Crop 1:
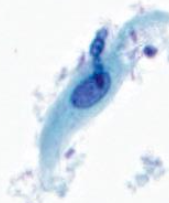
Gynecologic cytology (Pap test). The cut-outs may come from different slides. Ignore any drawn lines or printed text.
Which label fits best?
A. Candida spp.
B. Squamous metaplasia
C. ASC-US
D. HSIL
B. Squamous metaplasia
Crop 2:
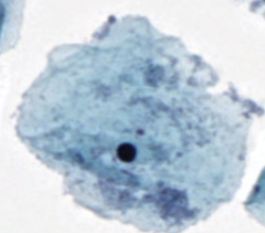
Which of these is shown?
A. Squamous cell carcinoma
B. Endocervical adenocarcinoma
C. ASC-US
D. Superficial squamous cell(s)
D. Superficial squamous cell(s)
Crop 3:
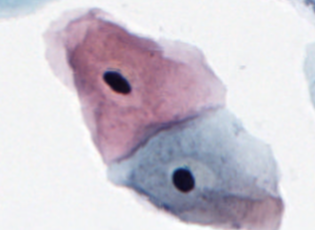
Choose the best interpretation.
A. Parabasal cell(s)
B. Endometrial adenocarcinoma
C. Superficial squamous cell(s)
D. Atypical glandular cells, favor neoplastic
C. Superficial squamous cell(s)